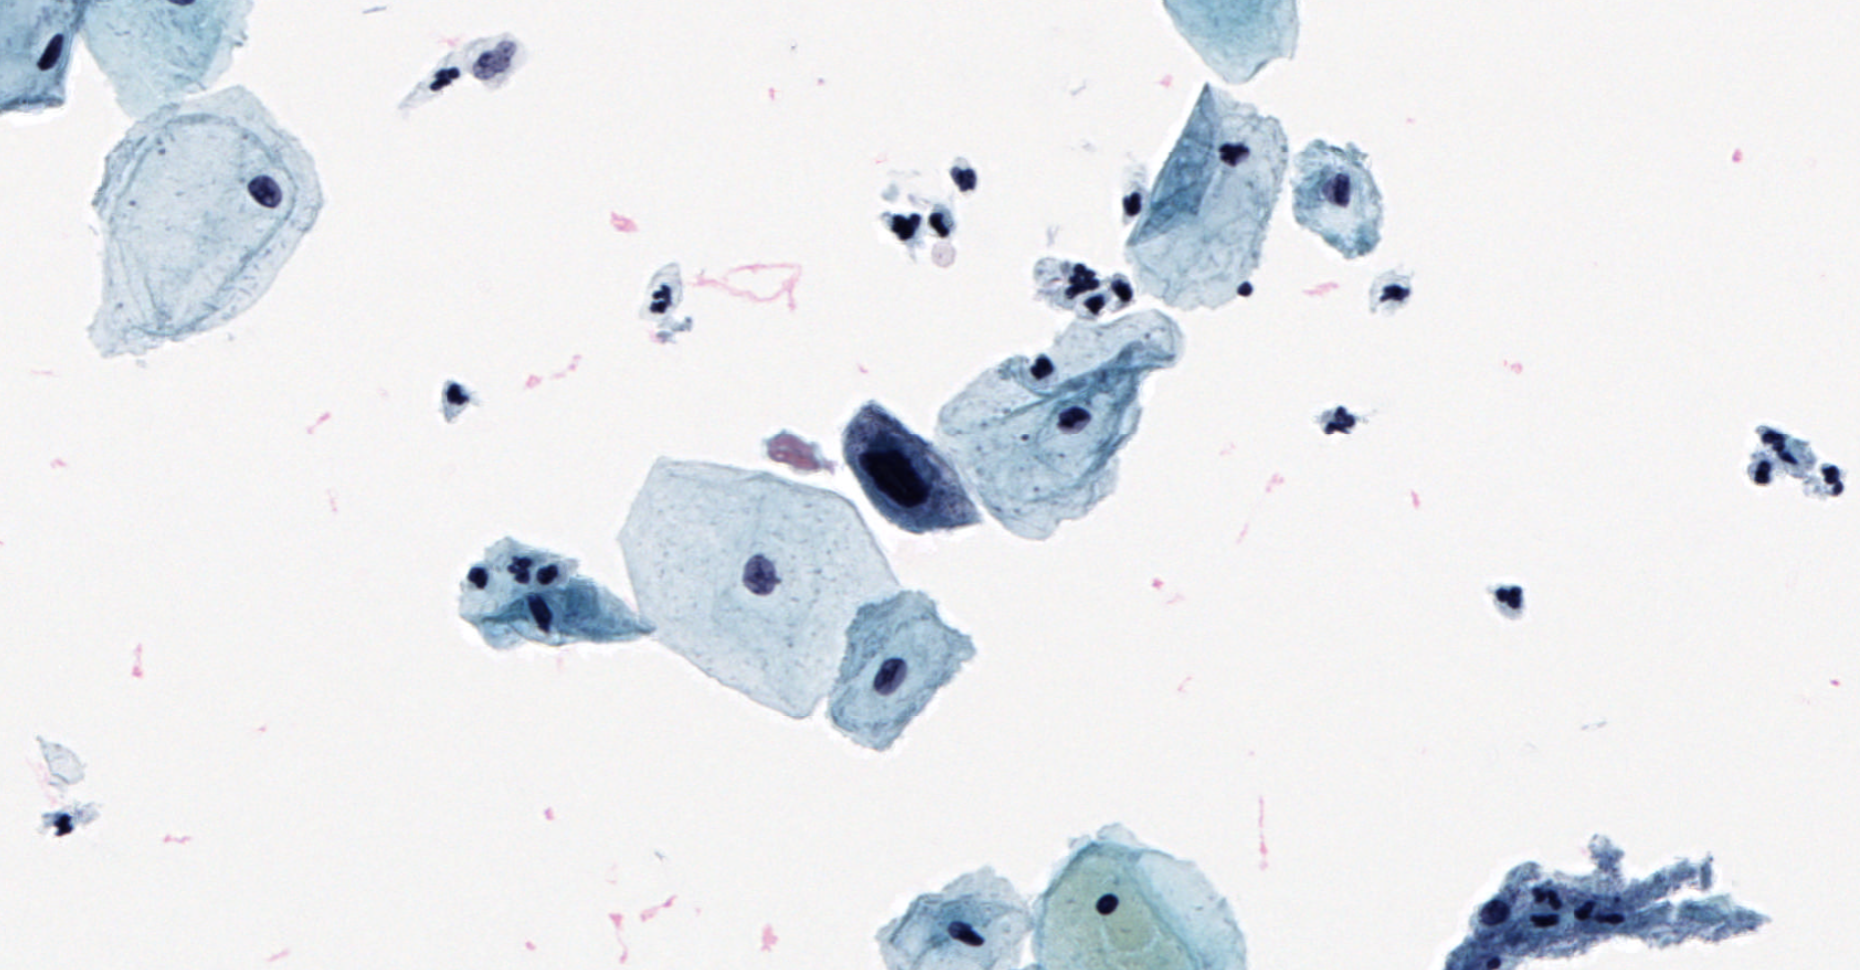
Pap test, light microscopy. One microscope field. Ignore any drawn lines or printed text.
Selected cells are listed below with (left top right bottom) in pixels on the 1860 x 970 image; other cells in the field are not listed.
- (70 62 369 372): intermediate squamous cell(s)
- (769 578 988 755): intermediate squamous cell(s)
- (800 377 1007 563): HSIL
- (1099 42 1530 344): superficial squamous cell(s)